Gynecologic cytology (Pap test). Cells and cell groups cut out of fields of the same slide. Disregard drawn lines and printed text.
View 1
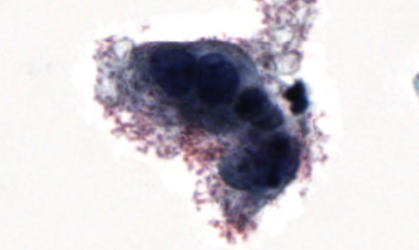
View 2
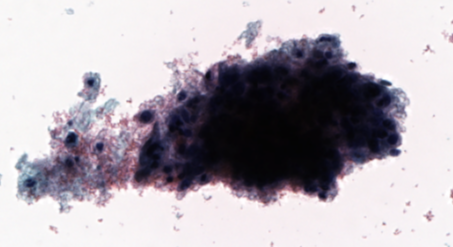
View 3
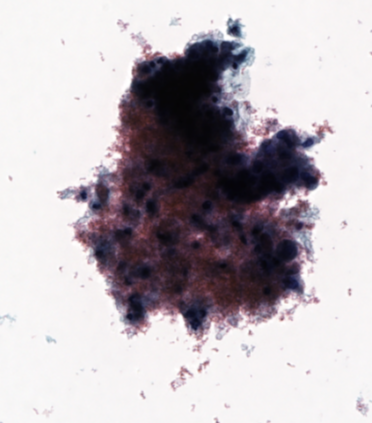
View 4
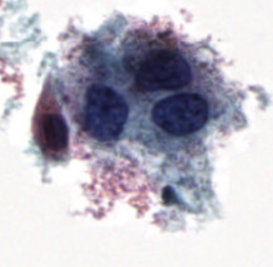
{"view_1": "squamous cell carcinoma", "view_2": "squamous cell carcinoma", "view_3": "squamous cell carcinoma", "view_4": "squamous cell carcinoma"}